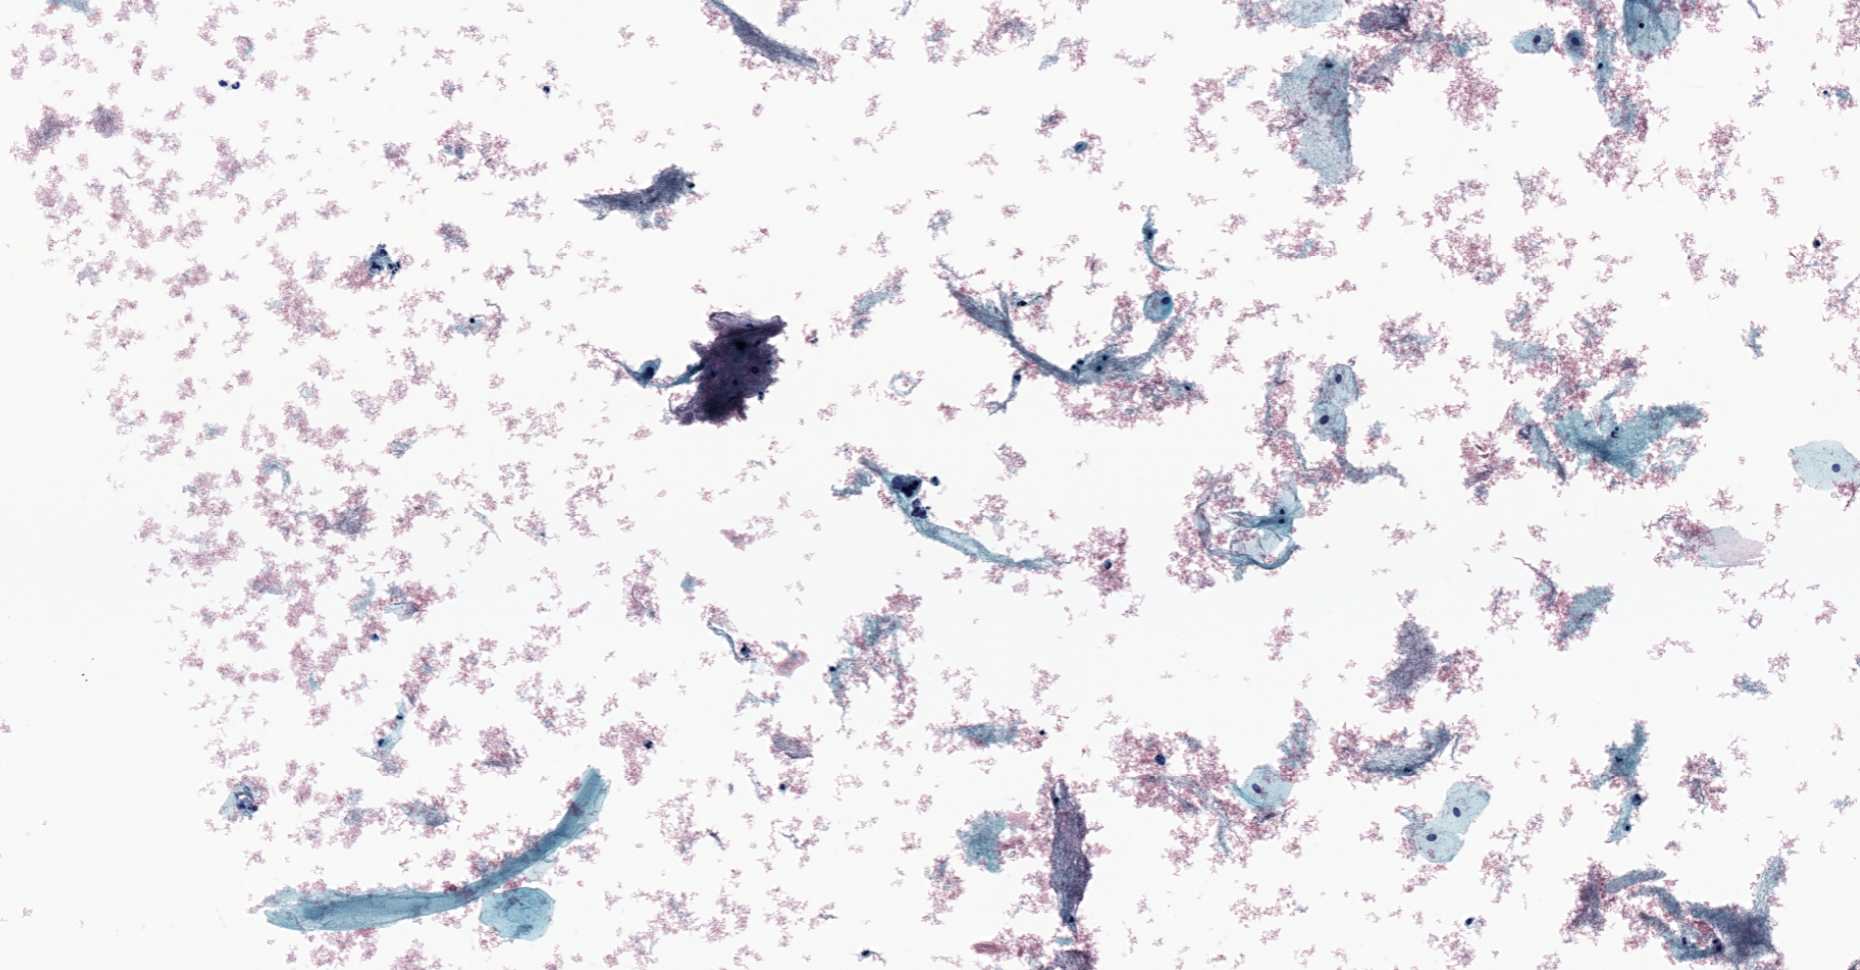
Cervical Pap test under the microscope.
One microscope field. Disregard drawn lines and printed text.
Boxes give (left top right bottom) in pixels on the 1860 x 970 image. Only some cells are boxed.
1. Squamous metaplasia: (614 340 667 401)